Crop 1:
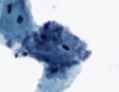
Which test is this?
Gynecologic cytology (Pap test).
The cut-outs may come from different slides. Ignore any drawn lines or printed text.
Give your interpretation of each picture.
Interpretation: shift in flora suggestive of bacterial vaginosis.
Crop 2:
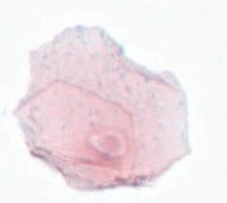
Superficial squamous cell(s).
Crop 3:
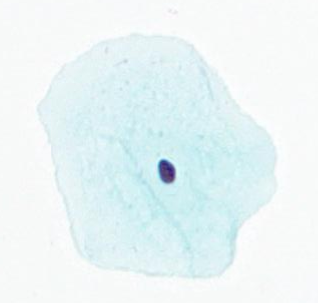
Seen here: superficial squamous cell(s) (category: normal cellular component).
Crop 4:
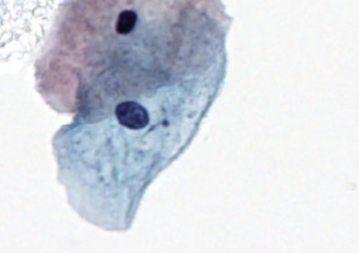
Intermediate squamous cell(s). Category: normal cellular component.
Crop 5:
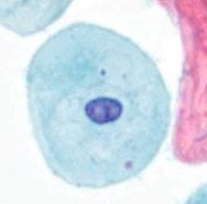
This shows intermediate squamous cell(s).